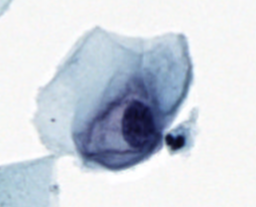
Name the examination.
Cervical Pap test under the microscope.
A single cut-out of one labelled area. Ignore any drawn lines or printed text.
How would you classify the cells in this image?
This shows low-grade squamous intraepithelial lesion (LSIL).